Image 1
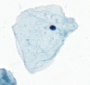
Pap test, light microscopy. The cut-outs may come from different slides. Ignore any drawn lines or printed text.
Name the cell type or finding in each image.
Read as superficial squamous cell(s).
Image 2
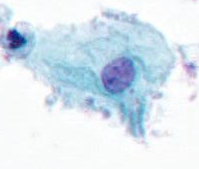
Intermediate squamous cell(s). Category: normal cellular component.
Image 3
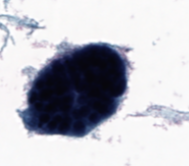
This shows atypical glandular cells, favor neoplastic.
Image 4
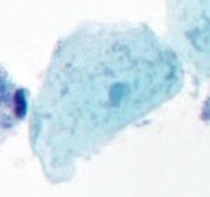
Seen here: superficial squamous cell(s) (category: normal cellular component).
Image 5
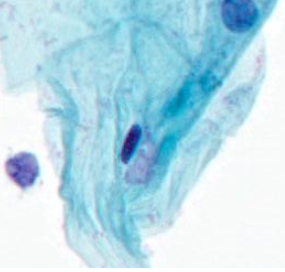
The finding here is superficial squamous cell(s).
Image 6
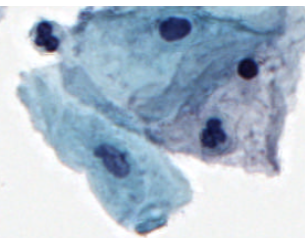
Interpretation: intermediate squamous cell(s).
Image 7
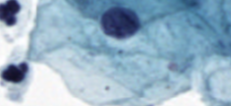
Seen here: intermediate squamous cell(s) (category: normal cellular component).
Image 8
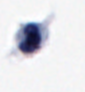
Neutrophil(s).